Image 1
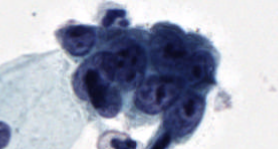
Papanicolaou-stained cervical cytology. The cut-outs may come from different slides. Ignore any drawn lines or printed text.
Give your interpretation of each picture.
Seen here: adenocarcinoma, NOS (category: epithelial cell abnormality, glandular).
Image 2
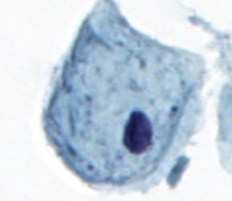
This shows intermediate squamous cell(s).
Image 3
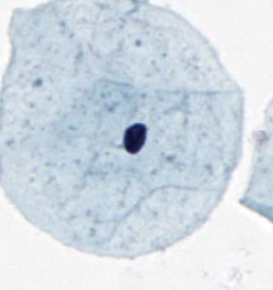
Seen here: superficial squamous cell(s) (category: normal cellular component).
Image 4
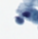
This shows Trichomonas vaginalis.
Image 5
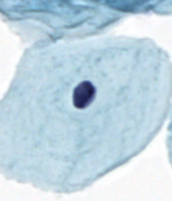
Interpretation: intermediate squamous cell(s).